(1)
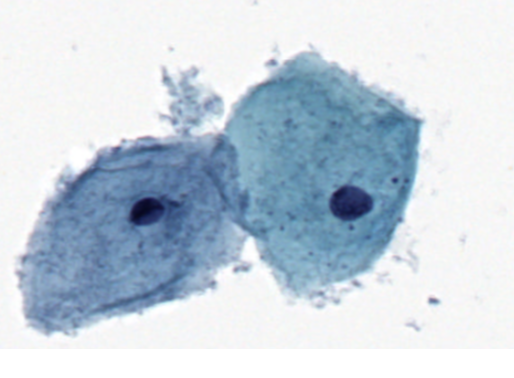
Cervical cytology, Papanicolaou stain.
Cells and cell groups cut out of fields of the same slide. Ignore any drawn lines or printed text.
Intermediate squamous cell(s).
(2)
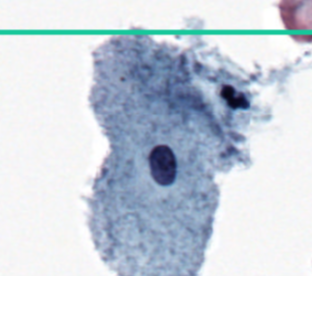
Interpretation: Gardnerella vaginalis (shift in flora suggestive of bacterial vaginosis).
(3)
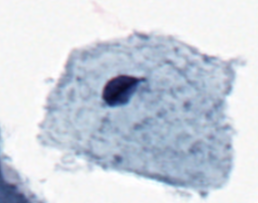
The finding here is intermediate squamous cell(s).
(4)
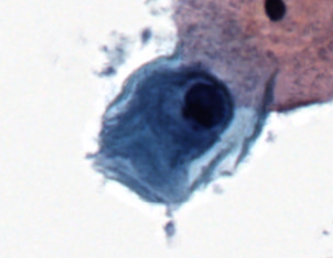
ASC-US. Category: epithelial cell abnormality, squamous.